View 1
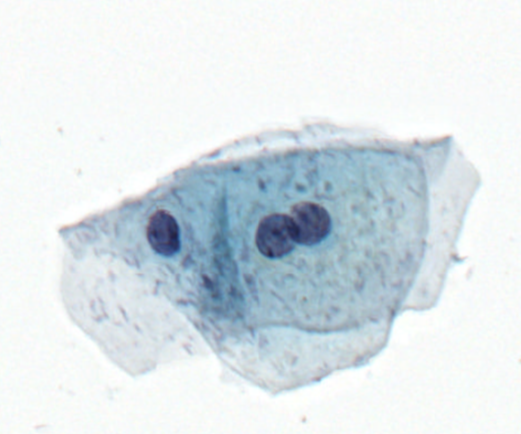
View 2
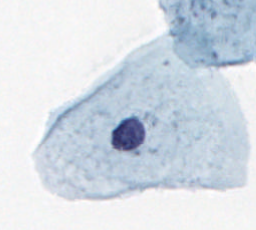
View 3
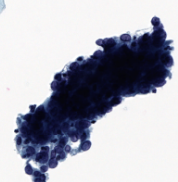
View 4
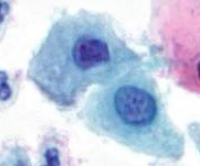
Pap test, light microscopy.
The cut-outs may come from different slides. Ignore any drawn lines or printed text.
View 1: intermediate squamous cell(s)
View 2: intermediate squamous cell(s)
View 3: HSIL
View 4: squamous metaplasia